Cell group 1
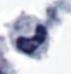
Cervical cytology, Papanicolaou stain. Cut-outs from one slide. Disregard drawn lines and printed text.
Interpretation: neutrophil(s).
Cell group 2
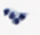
Neutrophil(s).
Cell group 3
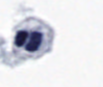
The finding here is neutrophil(s).
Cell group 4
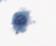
Parabasal cell(s).
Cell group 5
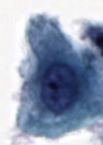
Intermediate squamous cell(s). Category: normal cellular component.